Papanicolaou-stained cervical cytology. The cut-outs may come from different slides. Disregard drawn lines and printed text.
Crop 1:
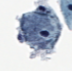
{"finding": "superficial squamous cell(s)", "category": "normal cellular component"}
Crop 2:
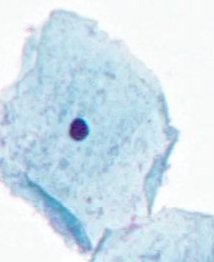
{"finding": "superficial squamous cell(s)", "category": "normal cellular component"}
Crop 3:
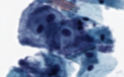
{"finding": "Gardnerella vaginalis", "category": "organism"}
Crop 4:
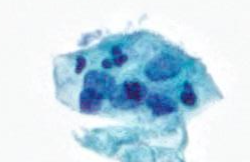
{"finding": "squamous metaplasia", "category": "non-neoplastic finding"}
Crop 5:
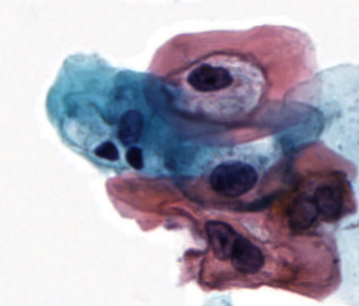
{"finding": "LSIL", "category": "epithelial cell abnormality, squamous"}
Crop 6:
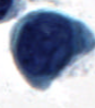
{"finding": "ASC-H", "category": "epithelial cell abnormality, squamous"}